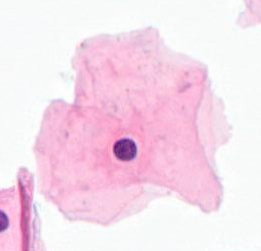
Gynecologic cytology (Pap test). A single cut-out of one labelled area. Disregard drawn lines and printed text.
Finding: superficial squamous cell(s)
Category: normal cellular component